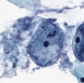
Papanicolaou-stained cervical cytology.
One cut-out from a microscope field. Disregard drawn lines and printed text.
The finding here is Gardnerella vaginalis.